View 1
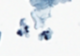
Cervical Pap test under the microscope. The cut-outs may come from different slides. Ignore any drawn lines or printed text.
Read as polymorphonuclear neutrophil(s).
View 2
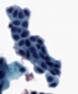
Squamous metaplasia. Category: non-neoplastic finding.
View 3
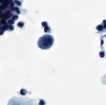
This shows basal cell(s).
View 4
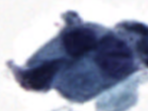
Read as endocervical glandular cell(s).
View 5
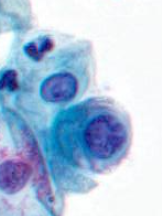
Read as high-grade squamous intraepithelial lesion (HSIL).
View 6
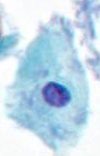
The finding here is intermediate squamous cell(s).